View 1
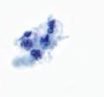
Gynecologic cytology (Pap test).
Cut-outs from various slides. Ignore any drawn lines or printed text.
The finding here is polymorphonuclear neutrophil(s).
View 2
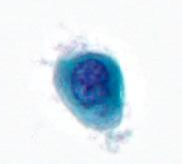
Interpretation: HSIL.
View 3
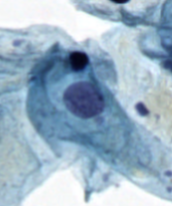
The finding here is atypical squamous cells of undetermined significance (ASC-US).
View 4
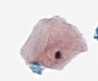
Superficial squamous cell(s). Category: normal cellular component.